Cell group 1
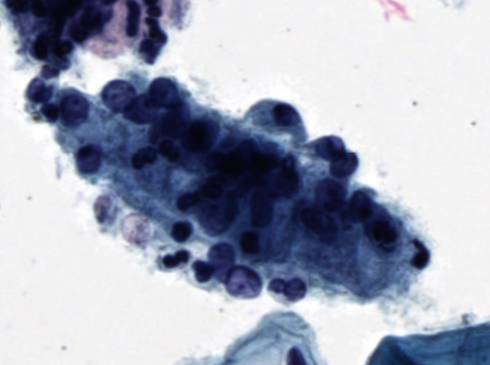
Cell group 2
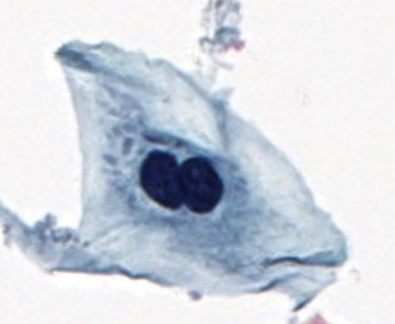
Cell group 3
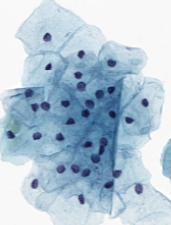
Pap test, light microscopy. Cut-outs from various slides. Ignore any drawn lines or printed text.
Cell group 1: endocervical cell(s)
Cell group 2: LSIL
Cell group 3: intermediate squamous cell(s)